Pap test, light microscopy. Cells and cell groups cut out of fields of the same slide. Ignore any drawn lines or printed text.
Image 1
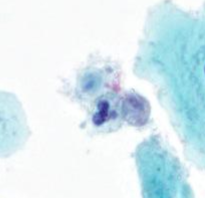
{"finding": "Trichomonas vaginalis", "category": "organism"}
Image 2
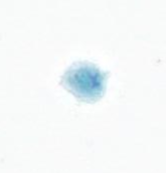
{"finding": "Trichomonas vaginalis", "category": "organism"}
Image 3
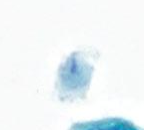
{"finding": "Trichomonas vaginalis", "category": "organism"}
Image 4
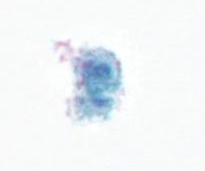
{"finding": "Trichomonas vaginalis", "category": "organism"}